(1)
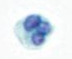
Cervical Pap test under the microscope.
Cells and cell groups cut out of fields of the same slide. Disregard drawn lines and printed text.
Interpretation: neutrophil(s).
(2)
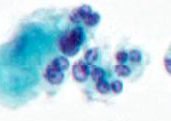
Neutrophil(s).
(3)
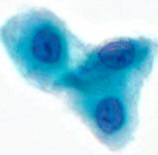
Squamous metaplasia. Category: non-neoplastic finding.